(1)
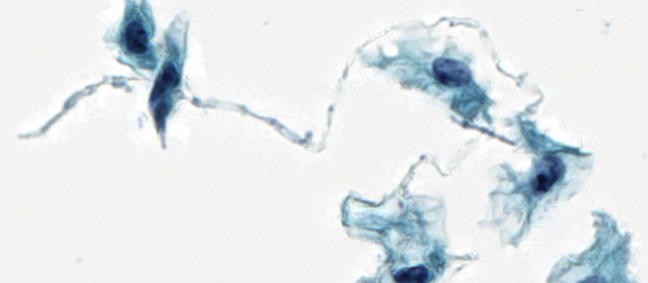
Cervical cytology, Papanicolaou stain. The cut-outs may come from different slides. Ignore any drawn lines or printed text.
{"finding": "Candida spp.", "category": "organism"}
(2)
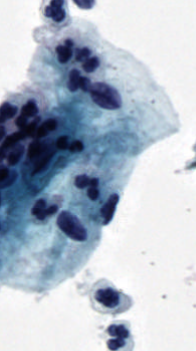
{"finding": "intermediate squamous cell(s)", "category": "normal cellular component"}
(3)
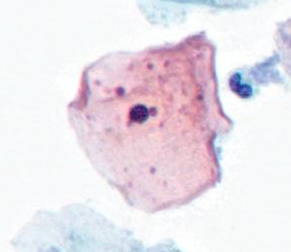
{"finding": "superficial squamous cell(s)", "category": "normal cellular component"}
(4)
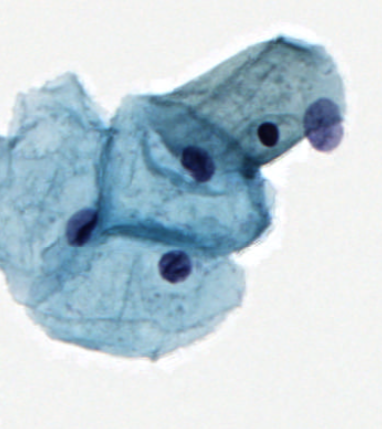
{"finding": "intermediate squamous cell(s)", "category": "normal cellular component"}
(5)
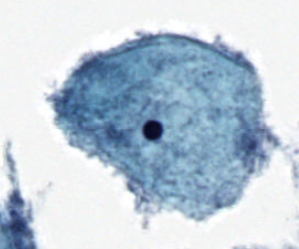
{"finding": "superficial squamous cell(s)", "category": "normal cellular component"}
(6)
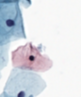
{"finding": "superficial squamous cell(s)", "category": "normal cellular component"}
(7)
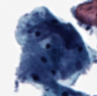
{"finding": "Gardnerella vaginalis", "category": "organism"}
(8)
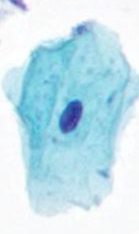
{"finding": "intermediate squamous cell(s)", "category": "normal cellular component"}